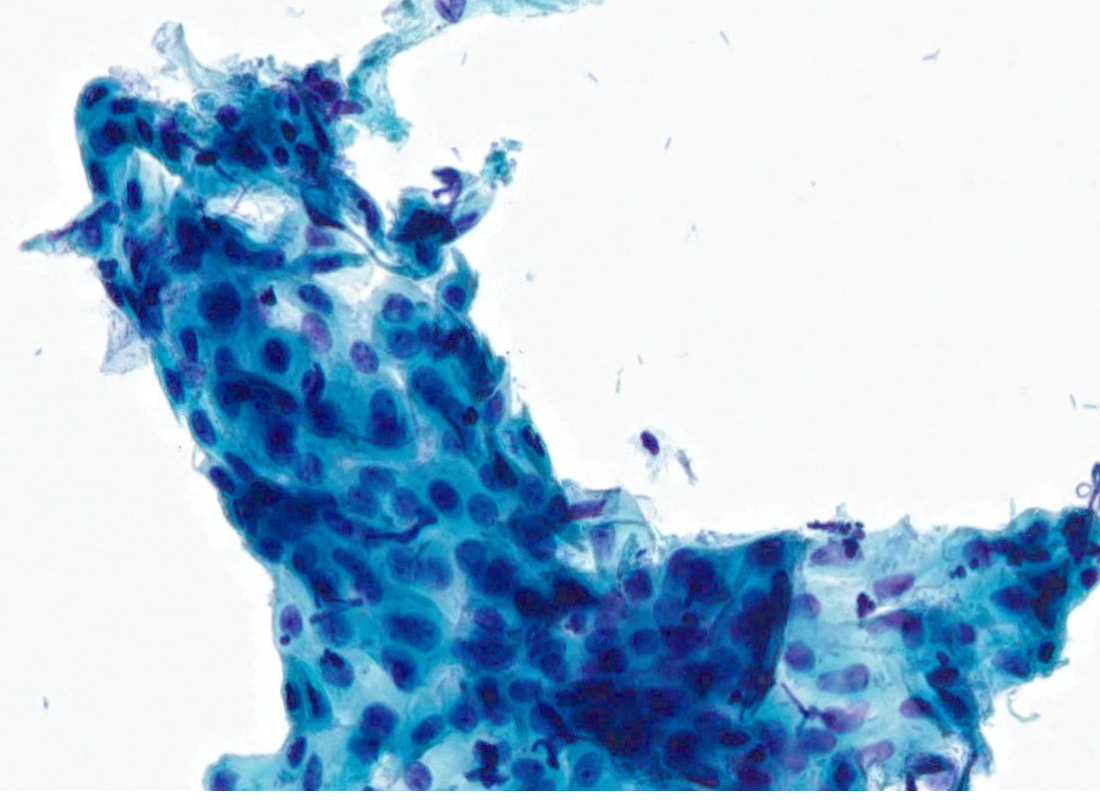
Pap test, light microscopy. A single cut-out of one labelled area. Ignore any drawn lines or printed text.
Read as squamous metaplasia.